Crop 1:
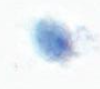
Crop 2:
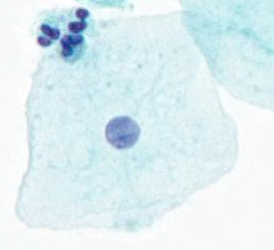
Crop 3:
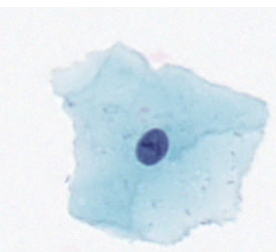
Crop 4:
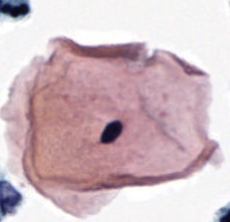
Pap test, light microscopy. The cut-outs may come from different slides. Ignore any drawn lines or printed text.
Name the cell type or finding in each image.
Crop 1: Trichomonas vaginalis
Crop 2: intermediate squamous cell(s)
Crop 3: intermediate squamous cell(s)
Crop 4: superficial squamous cell(s)